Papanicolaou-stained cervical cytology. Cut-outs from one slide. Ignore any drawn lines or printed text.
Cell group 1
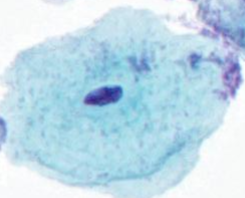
Seen here: superficial squamous cell(s) (category: normal cellular component).
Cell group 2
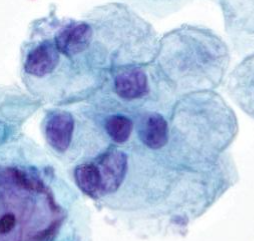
The finding here is endocervical glandular cell(s).
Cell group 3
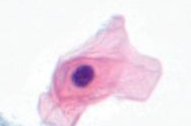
Atypical squamous cells of undetermined significance (ASC-US). Category: epithelial cell abnormality, squamous.
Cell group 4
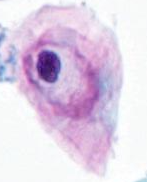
This shows atypical squamous cells of undetermined significance (ASC-US).
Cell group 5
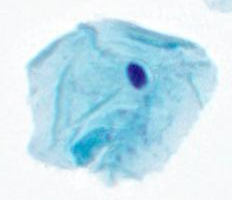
Superficial squamous cell(s).